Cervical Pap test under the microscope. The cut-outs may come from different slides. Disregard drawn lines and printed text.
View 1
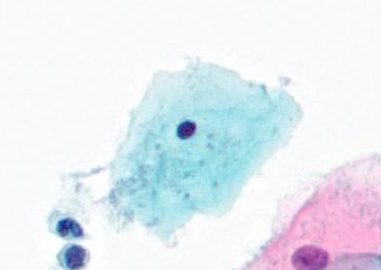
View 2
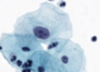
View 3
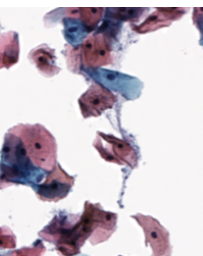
{"view_1": "superficial squamous cell(s)", "view_2": "LSIL", "view_3": "Candida spp."}